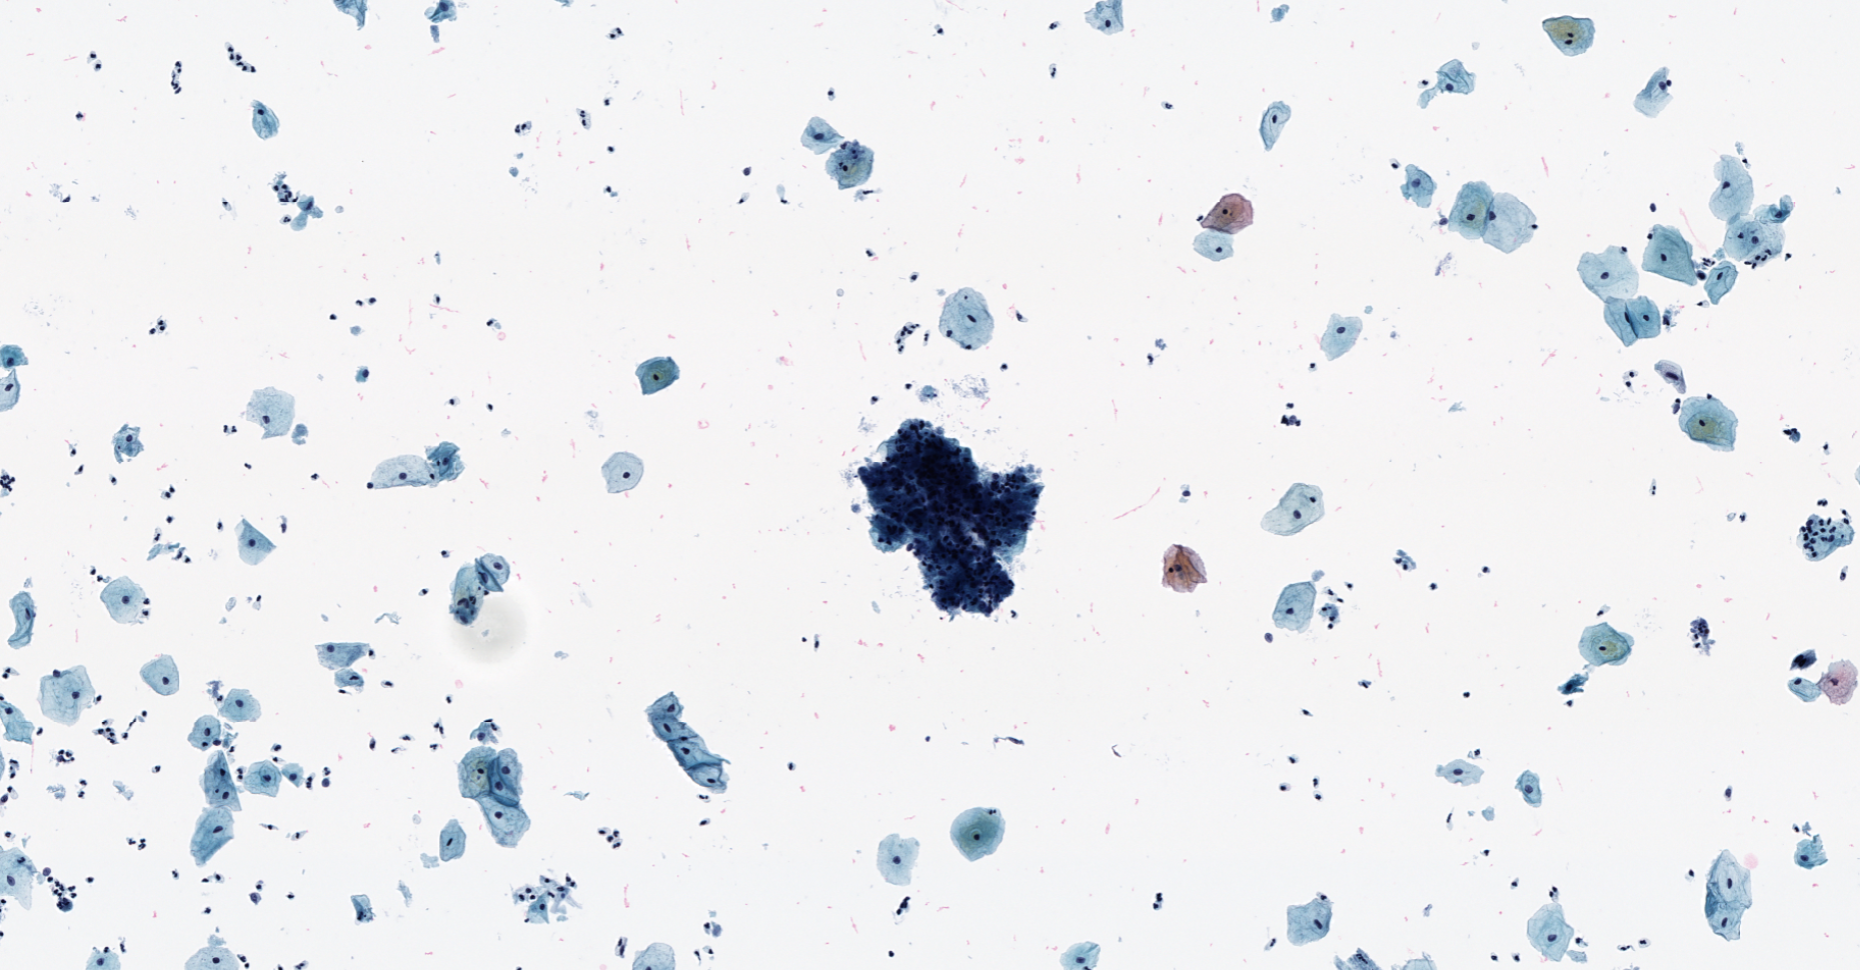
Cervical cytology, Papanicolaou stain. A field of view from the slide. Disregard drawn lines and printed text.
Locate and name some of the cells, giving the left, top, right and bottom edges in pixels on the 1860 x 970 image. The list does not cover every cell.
1. ASC-H: left=822, top=410, right=1095, bottom=639